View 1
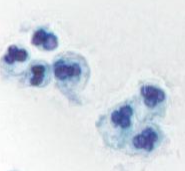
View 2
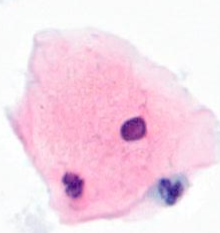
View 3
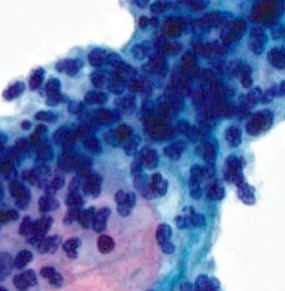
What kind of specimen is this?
Pap test, light microscopy.
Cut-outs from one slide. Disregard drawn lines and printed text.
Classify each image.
View 1: neutrophil(s)
View 2: superficial squamous cell(s)
View 3: neutrophil(s)